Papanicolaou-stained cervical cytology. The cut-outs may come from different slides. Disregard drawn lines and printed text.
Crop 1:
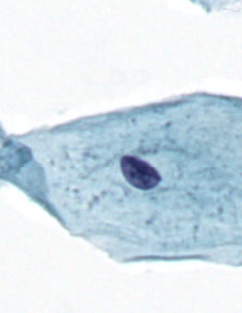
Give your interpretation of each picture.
Interpretation: intermediate squamous cell(s).
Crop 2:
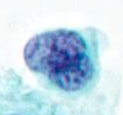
Read as HSIL.
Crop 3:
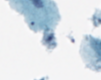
Interpretation: Trichomonas vaginalis.
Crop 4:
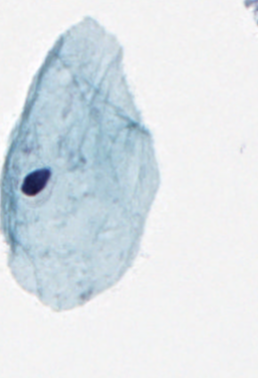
The finding here is intermediate squamous cell(s).
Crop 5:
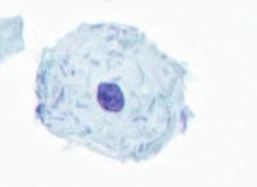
Intermediate squamous cell(s). Category: normal cellular component.
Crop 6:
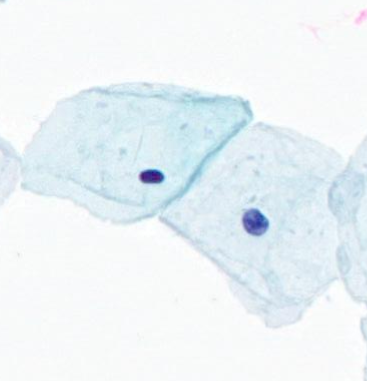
This shows superficial squamous cell(s).